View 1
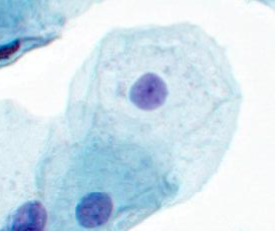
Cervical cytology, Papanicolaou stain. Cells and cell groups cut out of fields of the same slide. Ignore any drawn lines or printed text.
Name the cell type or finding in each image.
Interpretation: intermediate squamous cell(s).
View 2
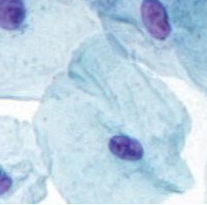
Read as intermediate squamous cell(s).
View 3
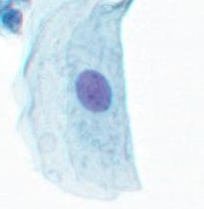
Intermediate squamous cell(s). Category: normal cellular component.
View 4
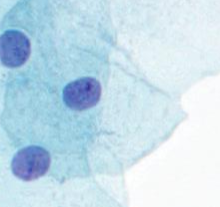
The finding here is intermediate squamous cell(s).
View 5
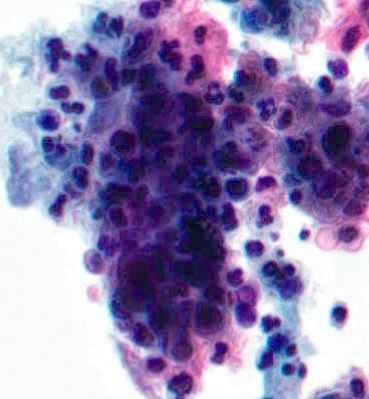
This shows squamous cell carcinoma (SCC).
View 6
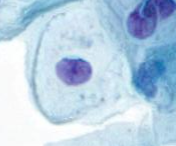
Seen here: atypical squamous cells of undetermined significance (ASC-US) (category: epithelial cell abnormality, squamous).